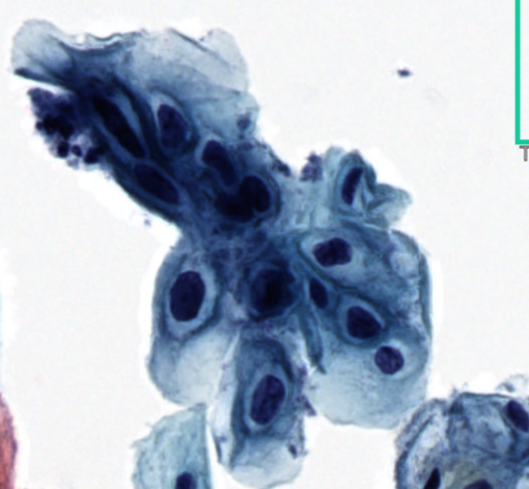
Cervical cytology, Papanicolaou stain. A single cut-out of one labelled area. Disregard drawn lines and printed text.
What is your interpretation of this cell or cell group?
Read as LSIL.